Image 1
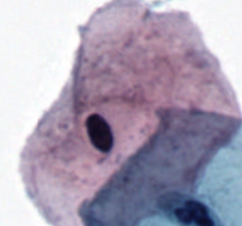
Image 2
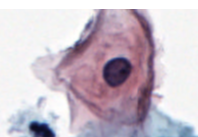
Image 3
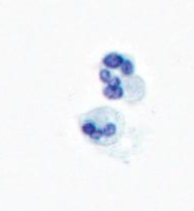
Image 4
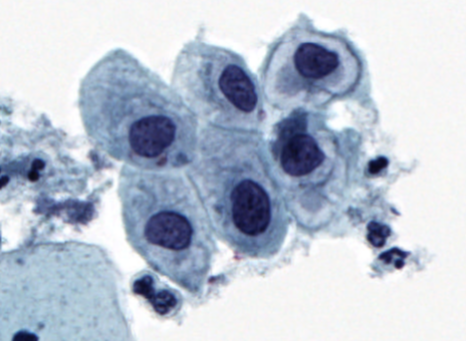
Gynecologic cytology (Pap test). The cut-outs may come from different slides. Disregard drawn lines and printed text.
Image 1: superficial squamous cell(s)
Image 2: intermediate squamous cell(s)
Image 3: neutrophil(s)
Image 4: ASC-H